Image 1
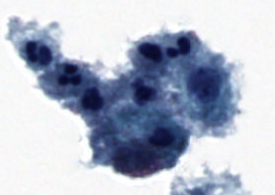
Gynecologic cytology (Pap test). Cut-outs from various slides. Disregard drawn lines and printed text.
Parabasal cell(s). Category: normal cellular component.
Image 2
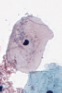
Superficial squamous cell(s).
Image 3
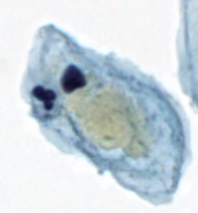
The finding here is superficial squamous cell(s).
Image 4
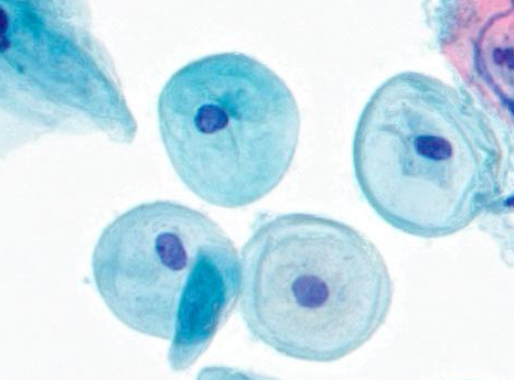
This shows intermediate squamous cell(s).
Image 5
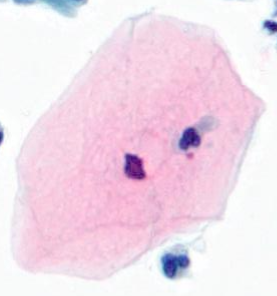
Read as superficial squamous cell(s).
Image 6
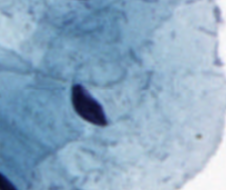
The finding here is superficial squamous cell(s).
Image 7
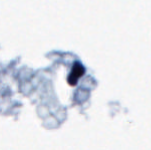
This shows neutrophil(s).
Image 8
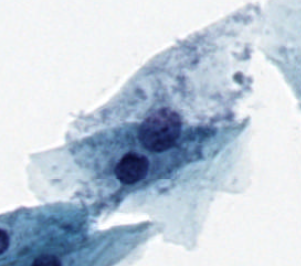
Intermediate squamous cell(s). Category: normal cellular component.